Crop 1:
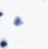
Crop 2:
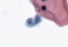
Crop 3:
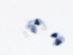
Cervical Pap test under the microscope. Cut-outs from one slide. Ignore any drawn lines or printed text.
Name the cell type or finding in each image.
Crop 1: Trichomonas vaginalis
Crop 2: Trichomonas vaginalis
Crop 3: Trichomonas vaginalis